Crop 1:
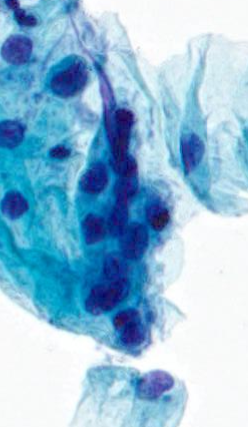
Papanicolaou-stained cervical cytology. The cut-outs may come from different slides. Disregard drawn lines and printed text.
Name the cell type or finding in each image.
The finding here is low-grade squamous intraepithelial lesion (LSIL).
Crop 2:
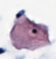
The finding here is superficial squamous cell(s).
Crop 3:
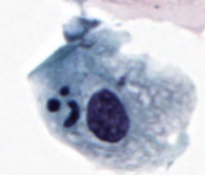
This shows squamous cell(s) with repair.
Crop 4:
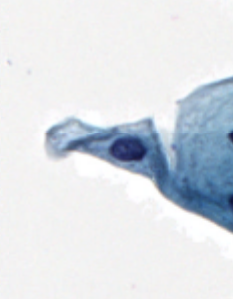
The finding here is intermediate squamous cell(s).
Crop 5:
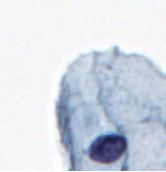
Read as intermediate squamous cell(s).
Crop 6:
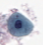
Read as squamous metaplasia.